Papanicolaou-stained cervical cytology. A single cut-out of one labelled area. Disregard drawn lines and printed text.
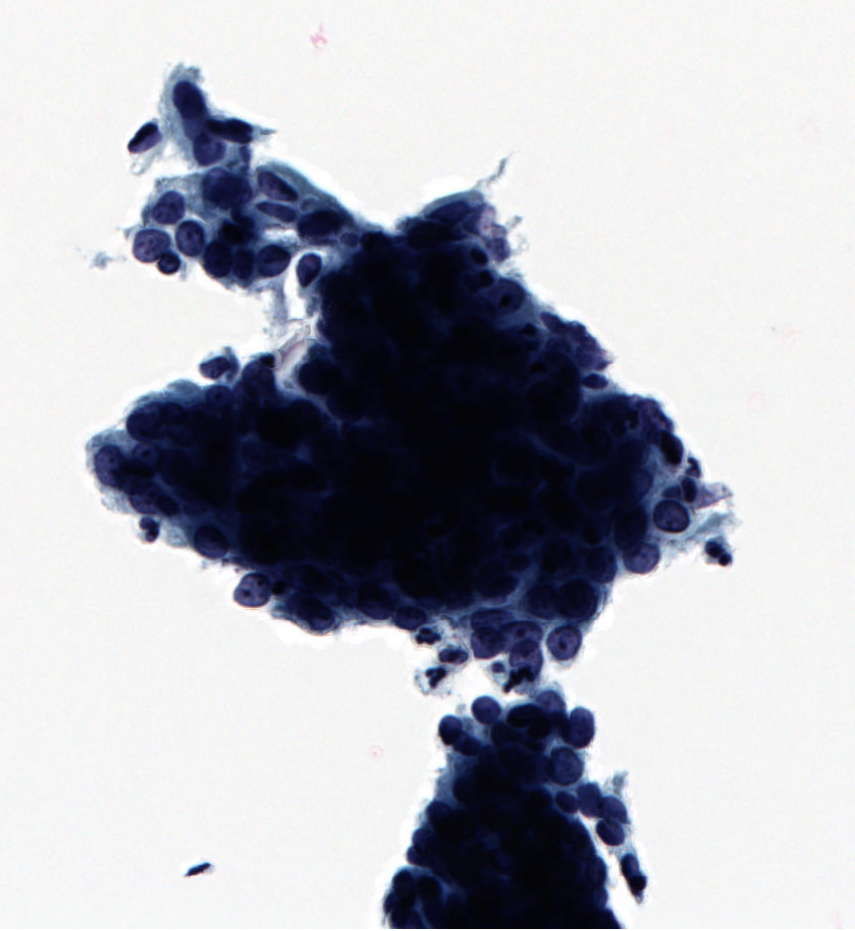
{"finding": "ASC-H", "category": "epithelial cell abnormality, squamous"}